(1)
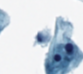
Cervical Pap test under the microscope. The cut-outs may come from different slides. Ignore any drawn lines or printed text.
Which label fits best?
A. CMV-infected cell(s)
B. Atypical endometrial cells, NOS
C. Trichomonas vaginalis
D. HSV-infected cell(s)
C. Trichomonas vaginalis
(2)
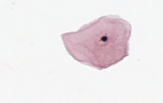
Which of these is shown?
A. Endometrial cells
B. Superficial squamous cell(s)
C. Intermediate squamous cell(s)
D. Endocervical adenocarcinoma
B. Superficial squamous cell(s)
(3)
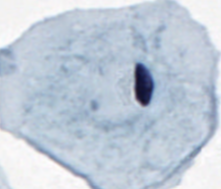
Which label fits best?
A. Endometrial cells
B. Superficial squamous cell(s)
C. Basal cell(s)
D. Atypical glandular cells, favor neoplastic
B. Superficial squamous cell(s)